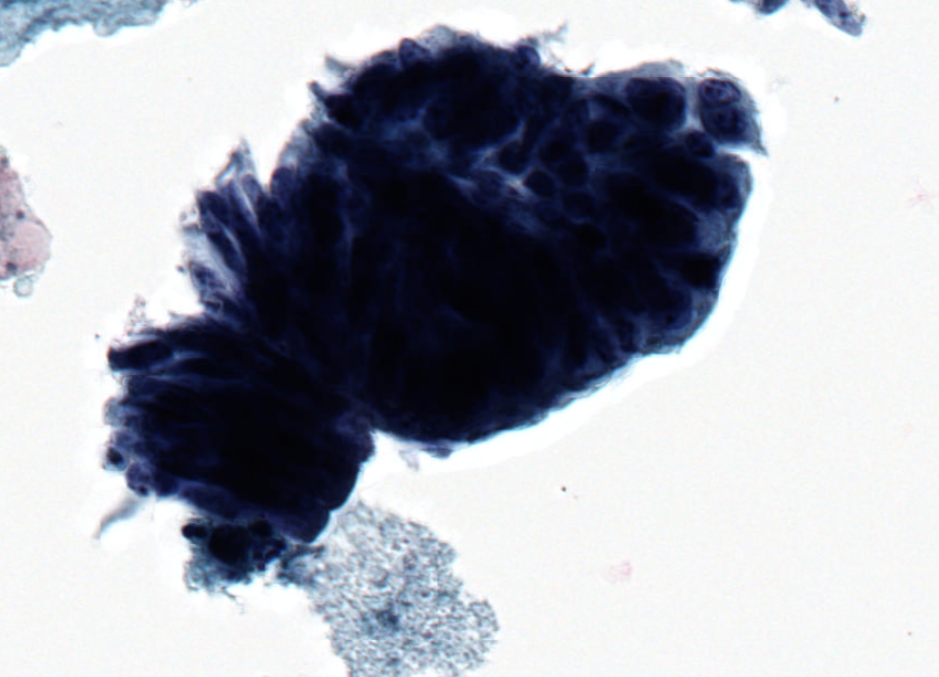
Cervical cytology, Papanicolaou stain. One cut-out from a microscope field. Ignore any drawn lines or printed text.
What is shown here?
Atypical glandular cells, favor neoplastic (AGC-FN).